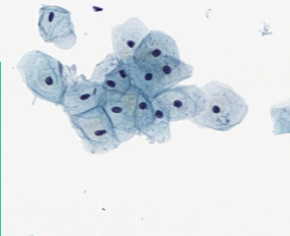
Pap test, light microscopy.
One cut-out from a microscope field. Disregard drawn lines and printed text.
Finding: intermediate squamous cell(s)
Category: normal cellular component